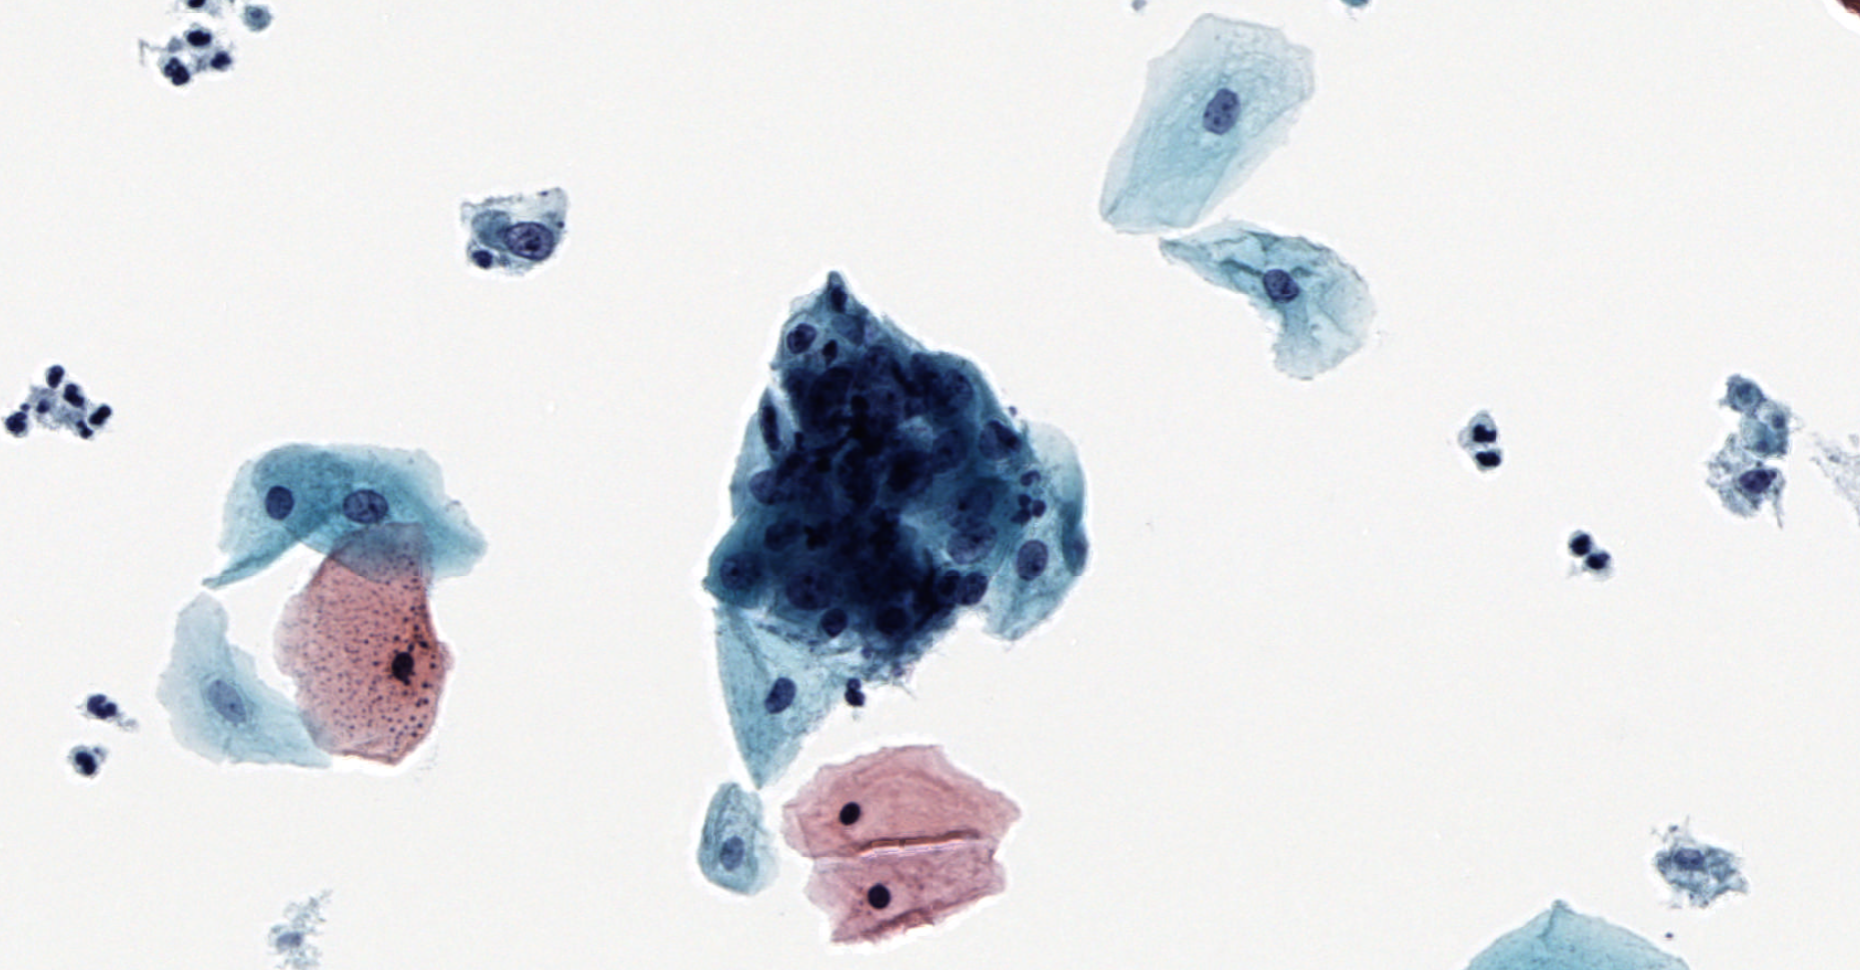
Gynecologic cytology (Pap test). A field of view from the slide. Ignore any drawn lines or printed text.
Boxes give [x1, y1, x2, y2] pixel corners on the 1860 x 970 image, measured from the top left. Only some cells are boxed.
Polymorphonuclear neutrophil(s) at [0, 364, 124, 495]
Intermediate squamous cell(s) at [108, 620, 332, 859]
Polymorphonuclear neutrophil(s) at [129, 15, 274, 142]
Intermediate squamous cell(s) at [224, 371, 502, 592]
Superficial squamous cell(s) at [753, 737, 1029, 943]
Intermediate squamous cell(s) at [1079, 2, 1355, 244]
Polymorphonuclear neutrophil(s) at [1437, 398, 1532, 504]
Polymorphonuclear neutrophil(s) at [1548, 522, 1663, 642]